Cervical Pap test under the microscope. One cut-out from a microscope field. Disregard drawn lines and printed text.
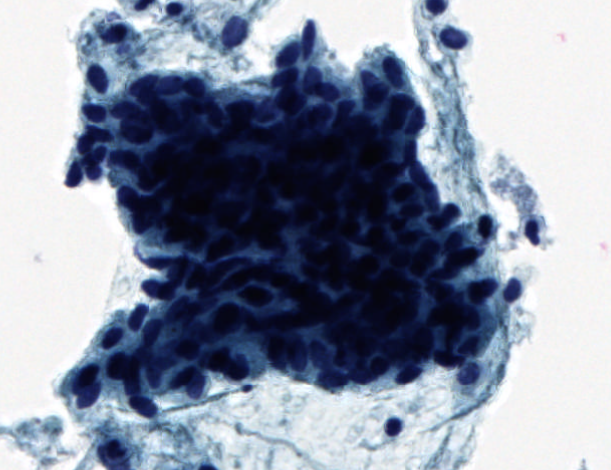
Read as parabasal cell(s).